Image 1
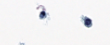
Cervical Pap test under the microscope.
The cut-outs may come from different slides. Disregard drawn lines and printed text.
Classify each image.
Interpretation: polymorphonuclear neutrophil(s).
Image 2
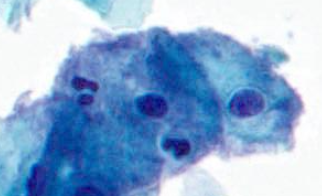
Seen here: Gardnerella vaginalis (shift in flora suggestive of bacterial vaginosis) (category: organism).
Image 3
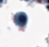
This shows basal cell(s).